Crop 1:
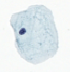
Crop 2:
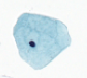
Cervical cytology, Papanicolaou stain.
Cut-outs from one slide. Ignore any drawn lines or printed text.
Crop 1: superficial squamous cell(s)
Crop 2: superficial squamous cell(s)